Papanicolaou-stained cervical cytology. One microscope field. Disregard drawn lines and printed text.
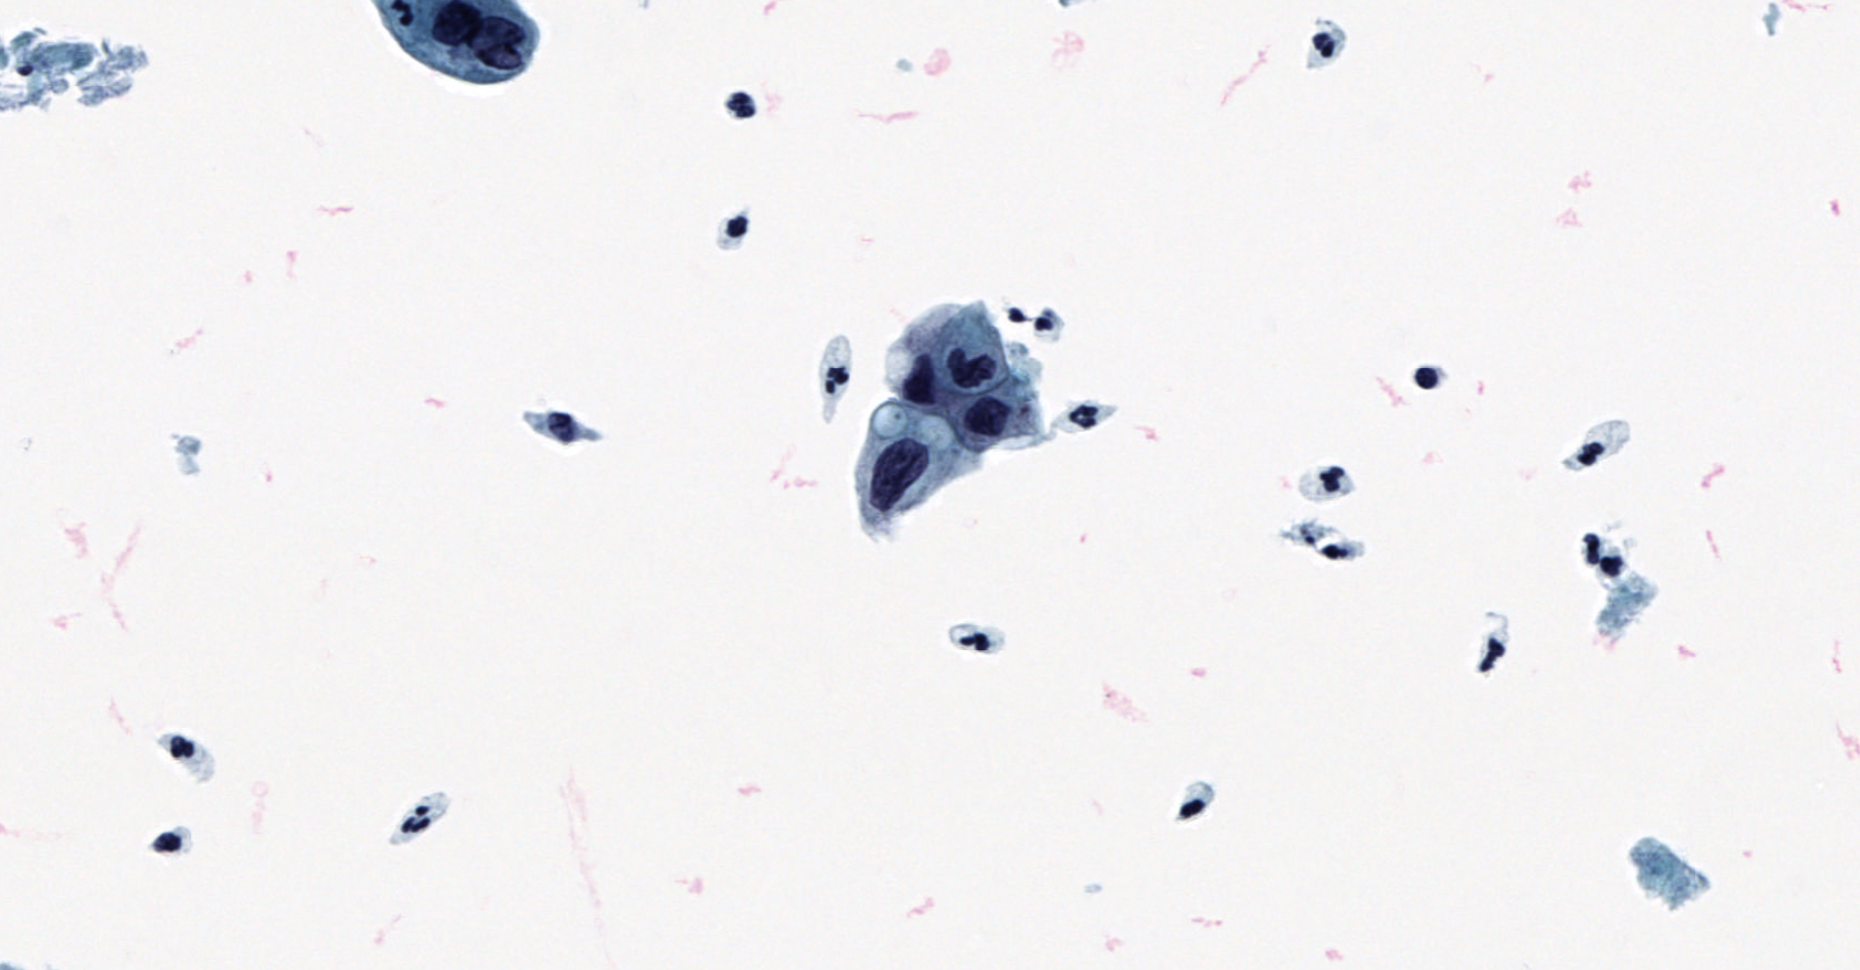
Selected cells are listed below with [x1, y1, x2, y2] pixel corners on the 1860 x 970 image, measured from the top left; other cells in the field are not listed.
High-grade squamous intraepithelial lesion (HSIL) at [754, 283, 1149, 547]